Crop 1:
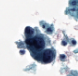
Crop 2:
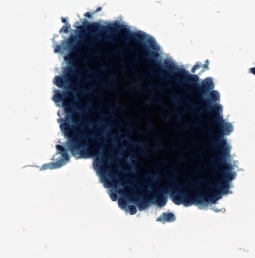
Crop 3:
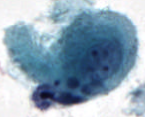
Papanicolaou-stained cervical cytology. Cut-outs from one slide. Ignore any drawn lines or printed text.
{"crop_1": "HSIL", "crop_2": "HSIL", "crop_3": "squamous cell(s) with repair"}